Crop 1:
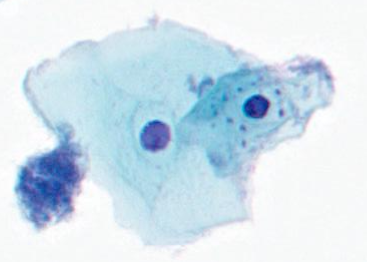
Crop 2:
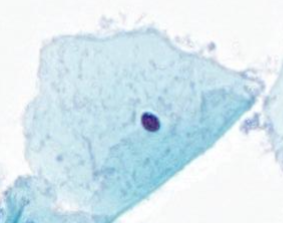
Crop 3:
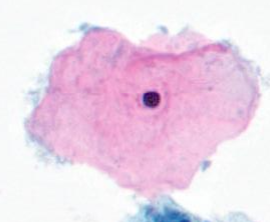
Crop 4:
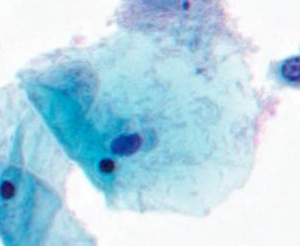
Papanicolaou-stained cervical cytology.
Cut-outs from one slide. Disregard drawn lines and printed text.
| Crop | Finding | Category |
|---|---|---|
| 1 | intermediate squamous cell(s) | normal cellular component |
| 2 | superficial squamous cell(s) | normal cellular component |
| 3 | superficial squamous cell(s) | normal cellular component |
| 4 | intermediate squamous cell(s) | normal cellular component |